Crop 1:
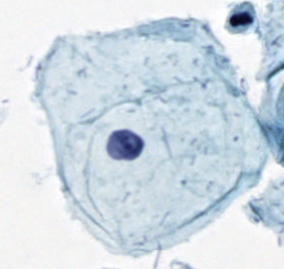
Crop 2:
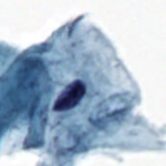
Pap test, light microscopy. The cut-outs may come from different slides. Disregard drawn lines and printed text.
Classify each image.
Crop 1: intermediate squamous cell(s)
Crop 2: intermediate squamous cell(s)